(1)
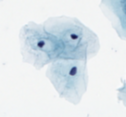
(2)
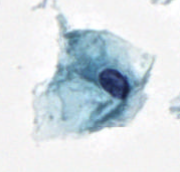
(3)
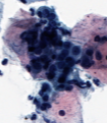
Pap test, light microscopy.
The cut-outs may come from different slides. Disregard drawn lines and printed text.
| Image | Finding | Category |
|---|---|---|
| 1 | superficial squamous cell(s) | normal cellular component |
| 2 | intermediate squamous cell(s) | normal cellular component |
| 3 | endocervical cell(s) | normal cellular component |